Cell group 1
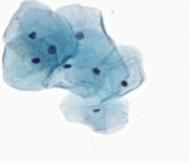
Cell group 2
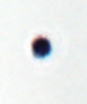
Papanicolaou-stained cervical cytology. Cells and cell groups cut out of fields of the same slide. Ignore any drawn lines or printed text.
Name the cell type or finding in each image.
Cell group 1: superficial squamous cell(s)
Cell group 2: lymphocyte(s)